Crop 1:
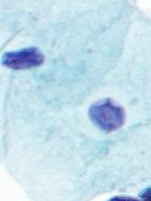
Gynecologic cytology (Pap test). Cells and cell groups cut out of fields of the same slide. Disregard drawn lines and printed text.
{"finding": "intermediate squamous cell(s)", "category": "normal cellular component"}
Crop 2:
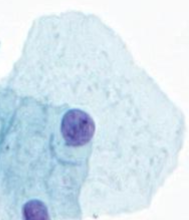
{"finding": "intermediate squamous cell(s)", "category": "normal cellular component"}
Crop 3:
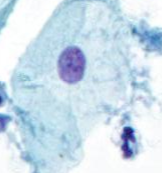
{"finding": "intermediate squamous cell(s)", "category": "normal cellular component"}
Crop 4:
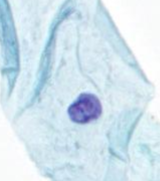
{"finding": "intermediate squamous cell(s)", "category": "normal cellular component"}
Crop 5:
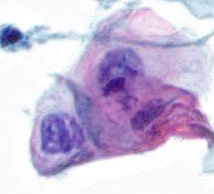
{"finding": "ASC-H", "category": "epithelial cell abnormality, squamous"}